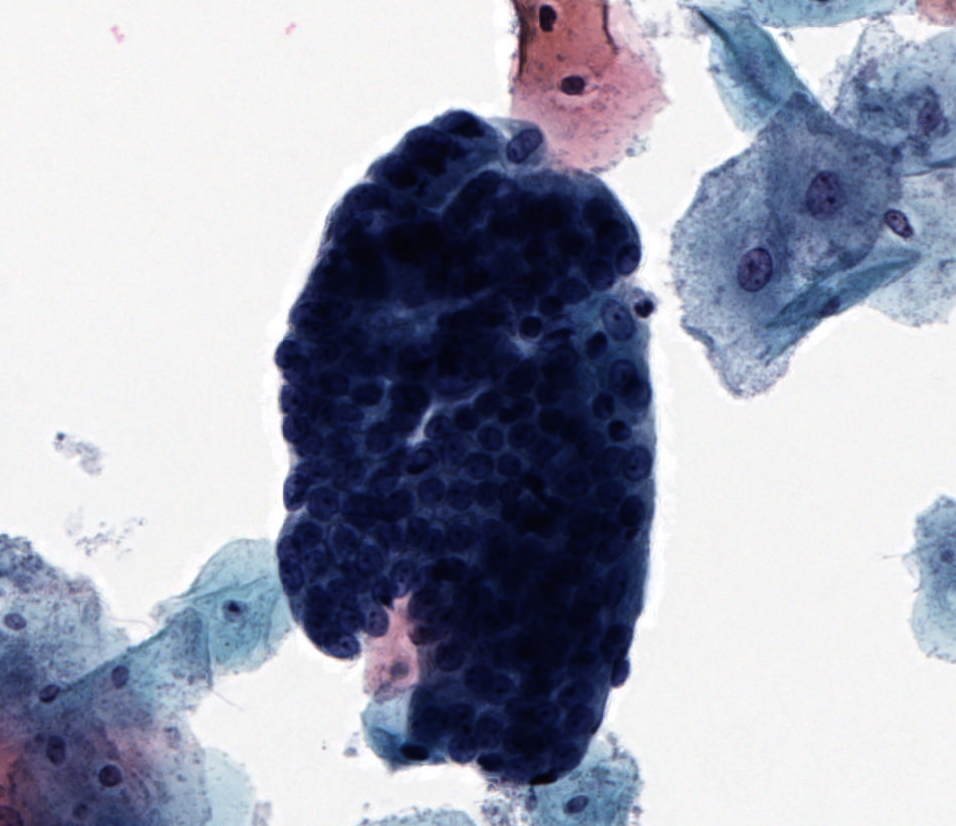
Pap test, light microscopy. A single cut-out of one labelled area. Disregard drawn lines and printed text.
Read as endometrial cells.